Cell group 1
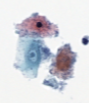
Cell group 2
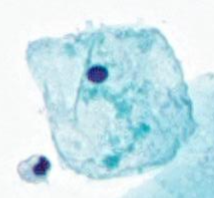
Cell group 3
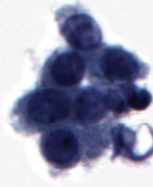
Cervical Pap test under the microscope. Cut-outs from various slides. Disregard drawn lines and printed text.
Cell group 1: shift in flora suggestive of bacterial vaginosis
Cell group 2: superficial squamous cell(s)
Cell group 3: endometrial cells